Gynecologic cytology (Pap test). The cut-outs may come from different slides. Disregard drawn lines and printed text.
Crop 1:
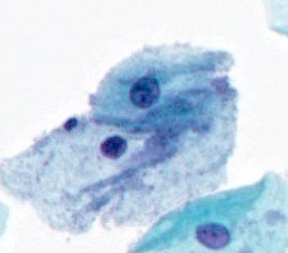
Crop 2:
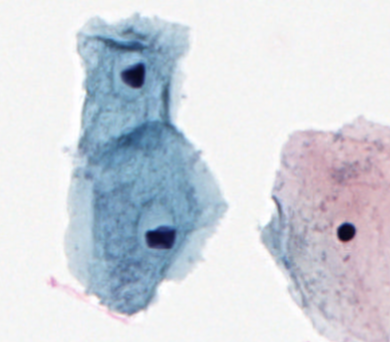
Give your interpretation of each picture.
Crop 1: Gardnerella vaginalis (shift in flora suggestive of bacterial vaginosis)
Crop 2: superficial squamous cell(s)